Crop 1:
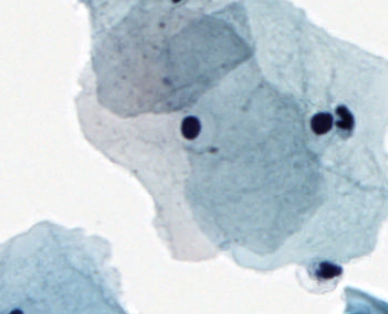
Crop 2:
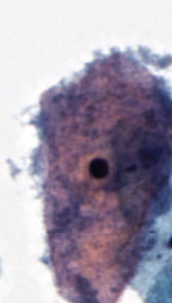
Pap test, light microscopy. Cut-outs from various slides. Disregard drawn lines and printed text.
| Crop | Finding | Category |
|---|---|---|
| 1 | superficial squamous cell(s) | normal cellular component |
| 2 | Gardnerella vaginalis (shift in flora suggestive of bacterial vaginosis) | organism |